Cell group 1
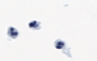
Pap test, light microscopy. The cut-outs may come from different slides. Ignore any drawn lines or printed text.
{"finding": "neutrophil(s)"}
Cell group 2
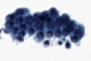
{"finding": "endocervical cell(s)", "category": "normal cellular component"}